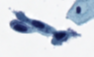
Gynecologic cytology (Pap test).
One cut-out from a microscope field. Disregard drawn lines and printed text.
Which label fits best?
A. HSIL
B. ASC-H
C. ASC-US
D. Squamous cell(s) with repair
B. ASC-H